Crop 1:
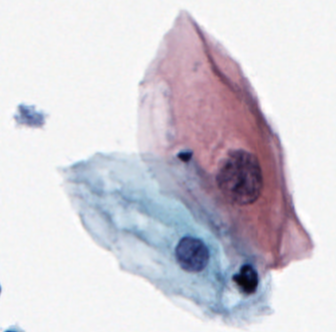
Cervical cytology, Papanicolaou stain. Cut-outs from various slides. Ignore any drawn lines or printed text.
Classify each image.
Intermediate squamous cell(s).
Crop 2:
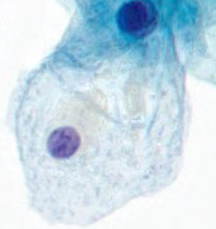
Interpretation: intermediate squamous cell(s).
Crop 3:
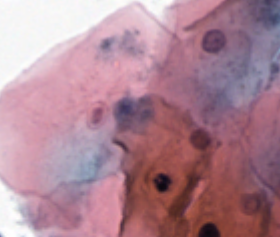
Trichomonas vaginalis.
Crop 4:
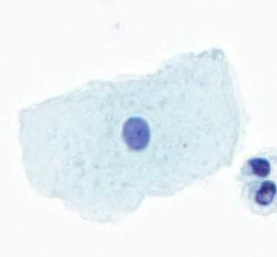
Intermediate squamous cell(s).
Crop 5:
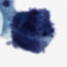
Interpretation: Gardnerella vaginalis (shift in flora suggestive of bacterial vaginosis).
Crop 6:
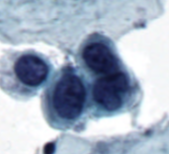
Atypical squamous cells, cannot exclude HSIL (ASC-H). Category: epithelial cell abnormality, squamous.